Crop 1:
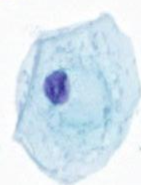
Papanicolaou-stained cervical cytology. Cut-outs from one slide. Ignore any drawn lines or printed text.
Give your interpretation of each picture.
The finding here is intermediate squamous cell(s).
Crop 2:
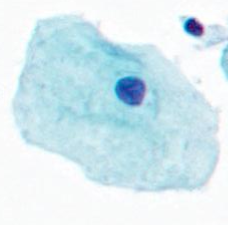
The finding here is intermediate squamous cell(s).
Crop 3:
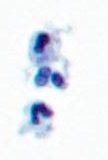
Neutrophil(s).
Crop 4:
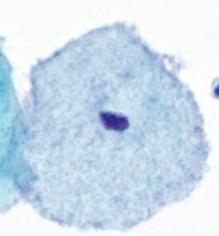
Seen here: Gardnerella vaginalis (category: organism).
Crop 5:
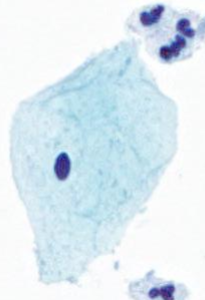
Intermediate squamous cell(s). Category: normal cellular component.
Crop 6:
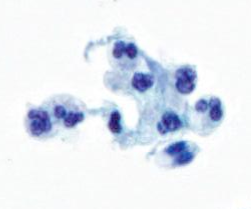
The finding here is neutrophil(s).